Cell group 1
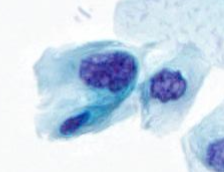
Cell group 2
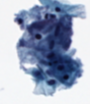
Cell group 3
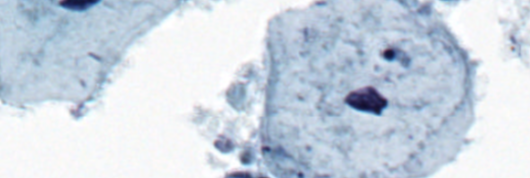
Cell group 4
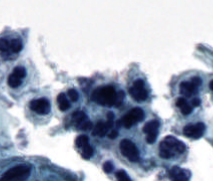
Cervical Pap test under the microscope.
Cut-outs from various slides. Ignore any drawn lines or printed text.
{"cell_group_1": "LSIL", "cell_group_2": "Gardnerella vaginalis", "cell_group_3": "superficial squamous cell(s)", "cell_group_4": "neutrophil(s)"}